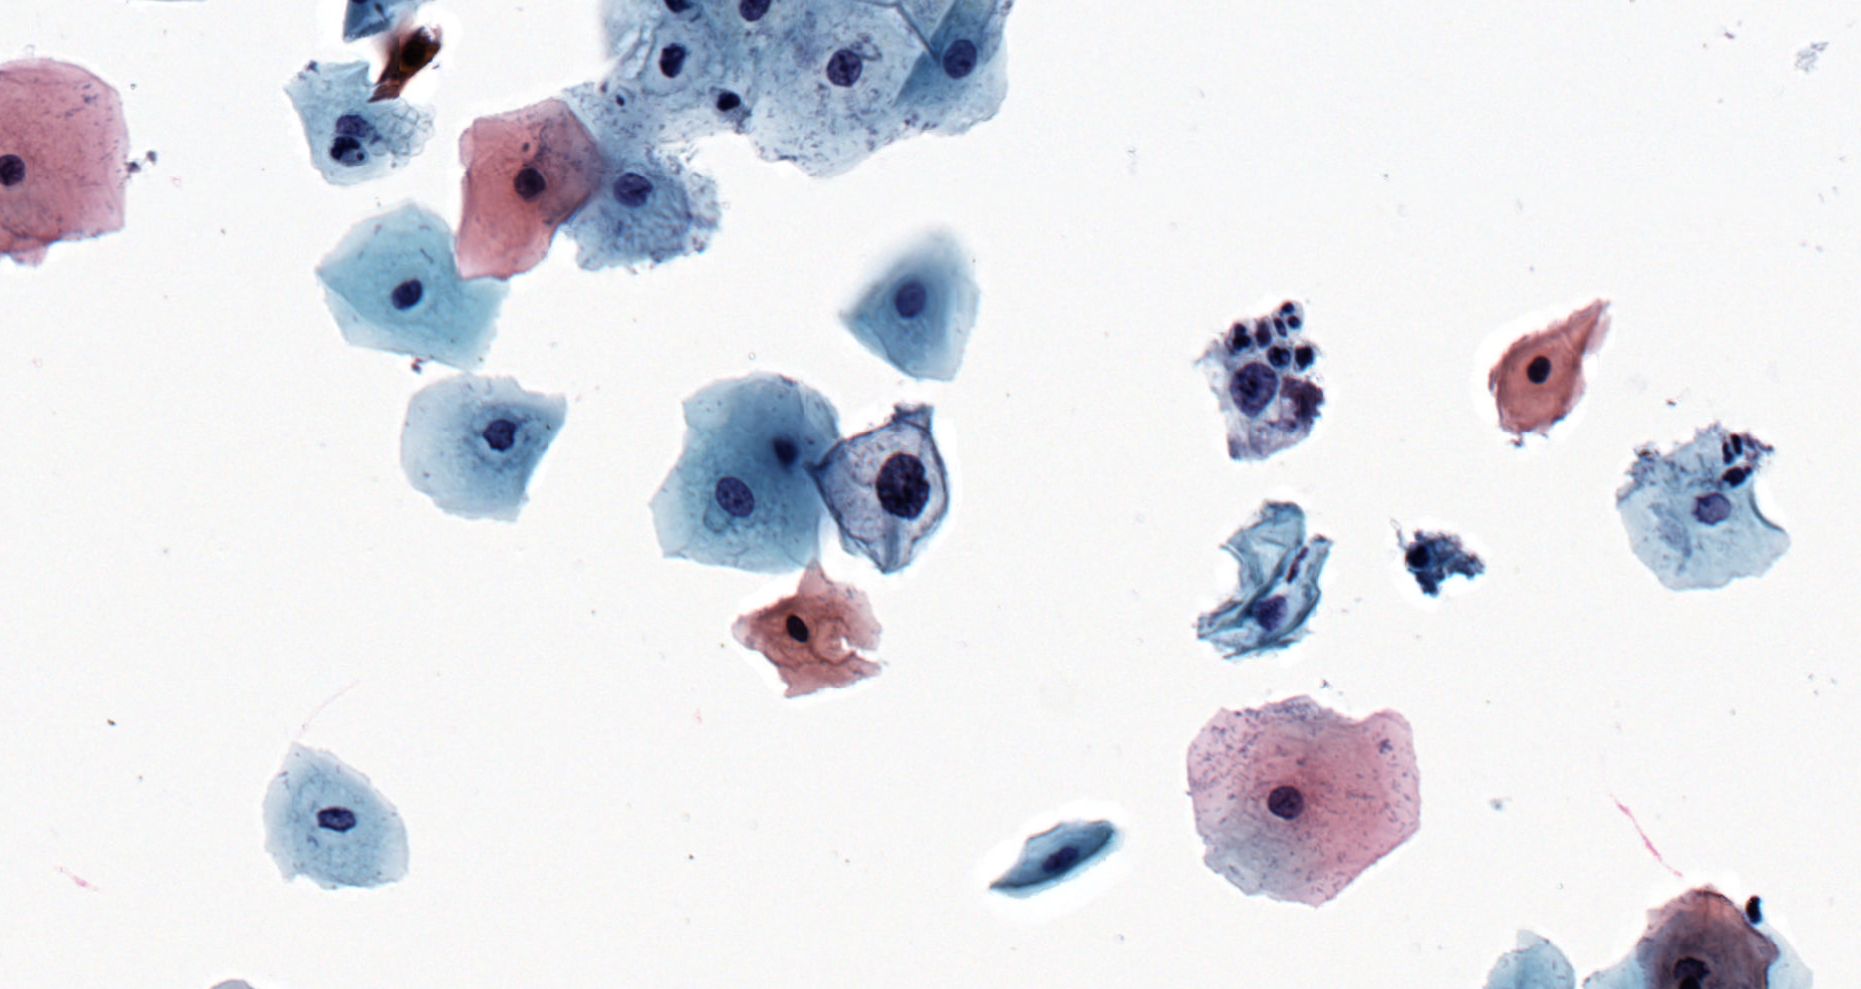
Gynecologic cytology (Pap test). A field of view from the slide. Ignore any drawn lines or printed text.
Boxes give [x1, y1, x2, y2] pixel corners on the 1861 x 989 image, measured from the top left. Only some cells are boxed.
Superficial squamous cell(s) at [432, 77, 620, 307]
Superficial squamous cell(s) at [1424, 250, 1636, 496]